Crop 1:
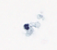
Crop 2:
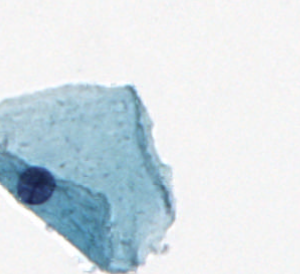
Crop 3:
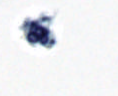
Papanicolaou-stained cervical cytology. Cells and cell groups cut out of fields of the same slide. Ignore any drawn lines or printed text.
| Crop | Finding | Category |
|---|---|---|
| 1 | polymorphonuclear neutrophil(s) | - |
| 2 | intermediate squamous cell(s) | normal cellular component |
| 3 | polymorphonuclear neutrophil(s) | - |